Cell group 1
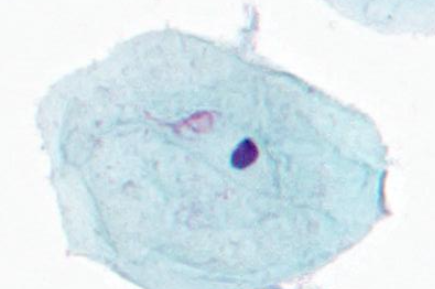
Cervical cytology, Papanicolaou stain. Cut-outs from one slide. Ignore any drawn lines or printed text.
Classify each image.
Seen here: superficial squamous cell(s) (category: normal cellular component).
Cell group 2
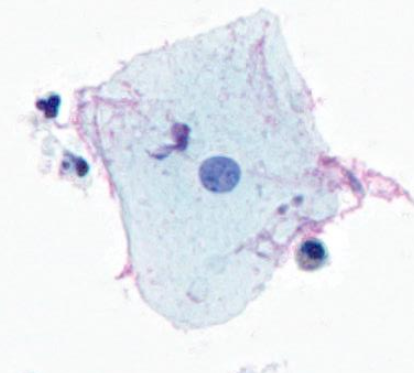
Seen here: intermediate squamous cell(s) (category: normal cellular component).
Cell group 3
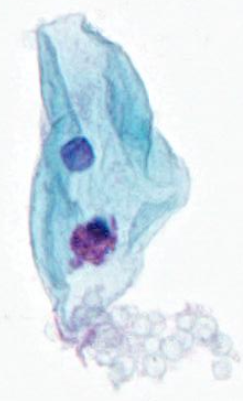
Interpretation: intermediate squamous cell(s).
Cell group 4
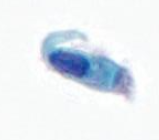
Interpretation: endocervical glandular cell(s).